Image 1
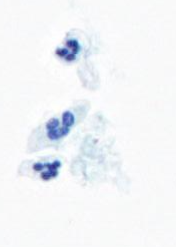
Gynecologic cytology (Pap test).
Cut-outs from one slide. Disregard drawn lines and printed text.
{"finding": "neutrophil(s)"}
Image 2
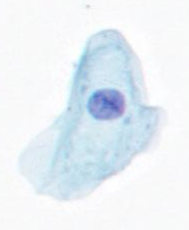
{"finding": "intermediate squamous cell(s)", "category": "normal cellular component"}
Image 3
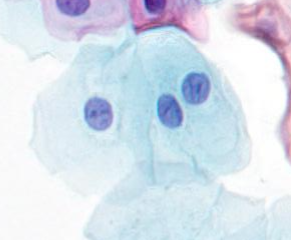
{"finding": "intermediate squamous cell(s)", "category": "normal cellular component"}
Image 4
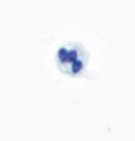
{"finding": "neutrophil(s)"}
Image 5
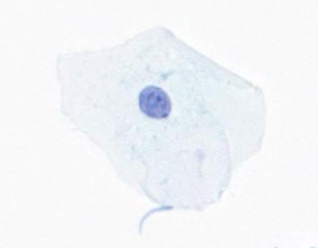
{"finding": "intermediate squamous cell(s)", "category": "normal cellular component"}
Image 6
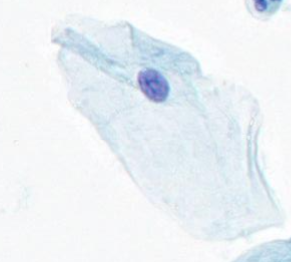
{"finding": "intermediate squamous cell(s)", "category": "normal cellular component"}
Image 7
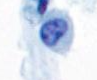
{"finding": "histiocyte(s)"}
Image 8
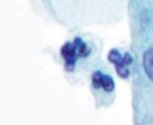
{"finding": "neutrophil(s)"}